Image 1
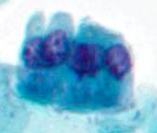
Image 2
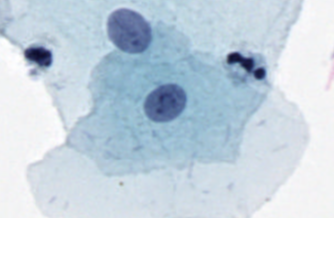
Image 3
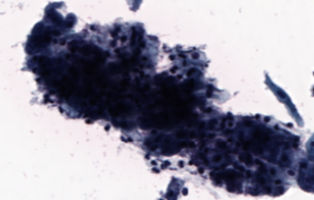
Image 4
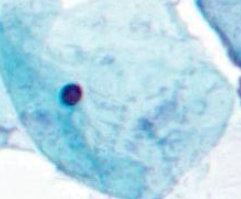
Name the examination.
Cervical cytology, Papanicolaou stain.
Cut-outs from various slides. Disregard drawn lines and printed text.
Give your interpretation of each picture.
Image 1: endocervical glandular cell(s)
Image 2: intermediate squamous cell(s)
Image 3: endocervical glandular cell(s)
Image 4: superficial squamous cell(s)